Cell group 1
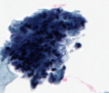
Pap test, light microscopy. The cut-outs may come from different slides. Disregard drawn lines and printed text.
Polymorphonuclear neutrophil(s).
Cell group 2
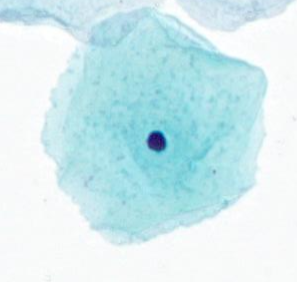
Superficial squamous cell(s). Category: normal cellular component.
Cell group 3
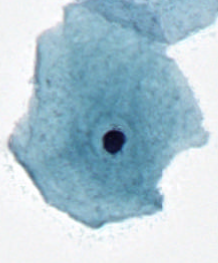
Superficial squamous cell(s). Category: normal cellular component.